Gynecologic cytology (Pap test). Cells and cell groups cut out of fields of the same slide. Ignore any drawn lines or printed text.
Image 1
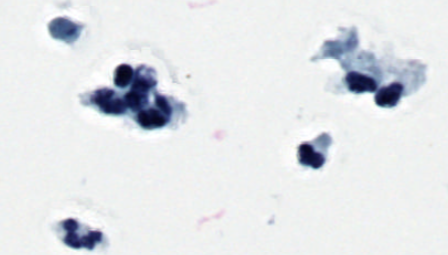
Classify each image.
The finding here is neutrophil(s).
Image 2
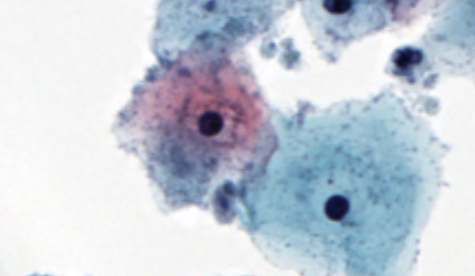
Read as shift in flora suggestive of bacterial vaginosis.